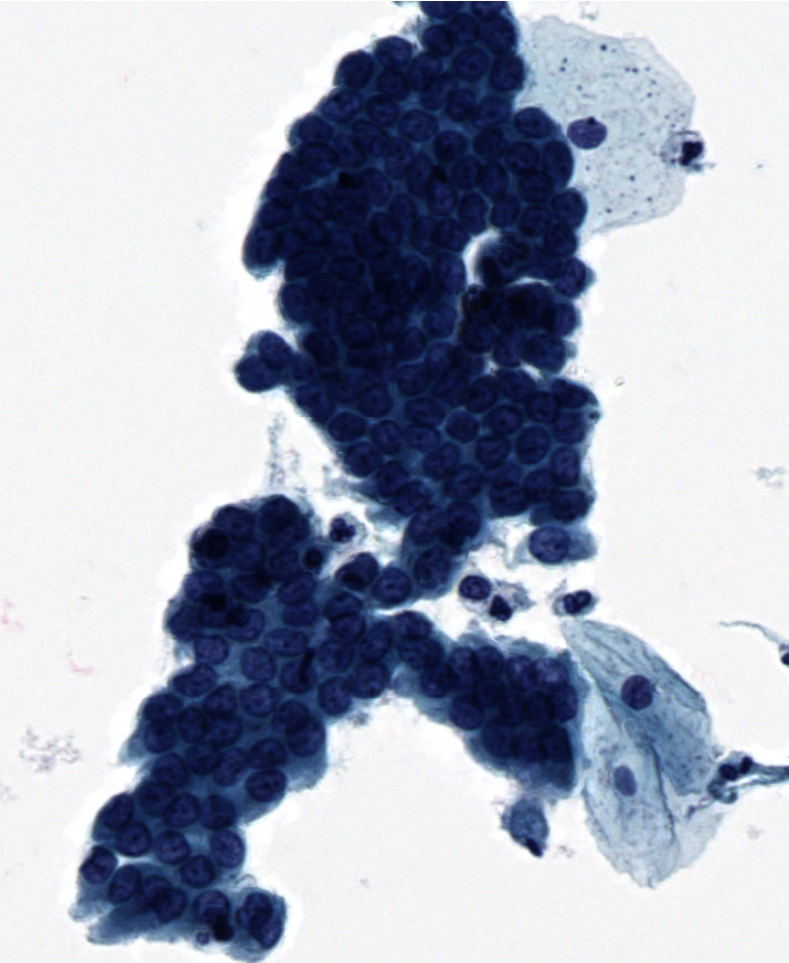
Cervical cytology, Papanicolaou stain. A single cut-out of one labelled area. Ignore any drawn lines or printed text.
Endocervical glandular cell(s). Category: normal cellular component.